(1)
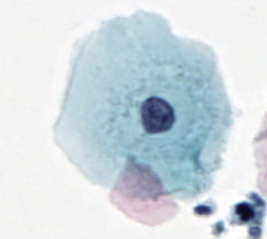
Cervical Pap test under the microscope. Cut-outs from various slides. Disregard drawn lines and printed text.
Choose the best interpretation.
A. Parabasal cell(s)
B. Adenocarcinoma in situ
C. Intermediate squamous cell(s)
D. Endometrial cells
C. Intermediate squamous cell(s)
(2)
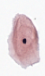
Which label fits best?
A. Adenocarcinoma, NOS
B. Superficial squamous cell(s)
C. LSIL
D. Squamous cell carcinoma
B. Superficial squamous cell(s)